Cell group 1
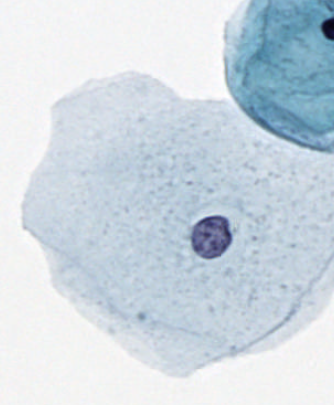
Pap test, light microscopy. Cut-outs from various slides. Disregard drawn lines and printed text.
Intermediate squamous cell(s).
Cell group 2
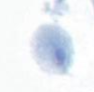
Seen here: Trichomonas vaginalis (category: organism).
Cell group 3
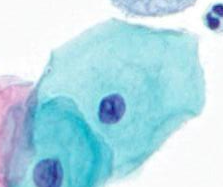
Read as intermediate squamous cell(s).
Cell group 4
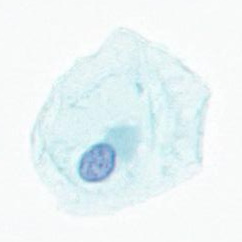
Read as intermediate squamous cell(s).